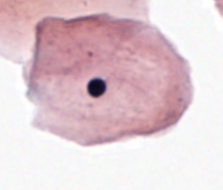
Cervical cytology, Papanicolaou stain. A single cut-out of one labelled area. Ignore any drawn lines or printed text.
Finding: superficial squamous cell(s)
Category: normal cellular component